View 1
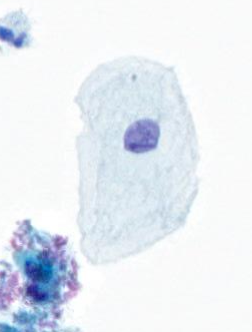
Cervical cytology, Papanicolaou stain.
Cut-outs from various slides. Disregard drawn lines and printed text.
Finding: intermediate squamous cell(s)
Category: normal cellular component
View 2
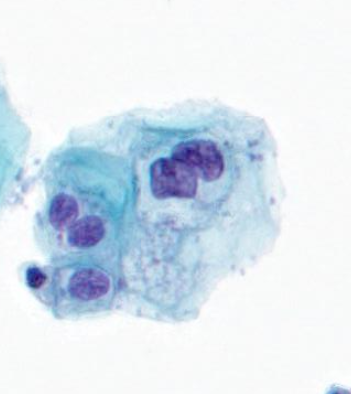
Finding: LSIL
Category: epithelial cell abnormality, squamous
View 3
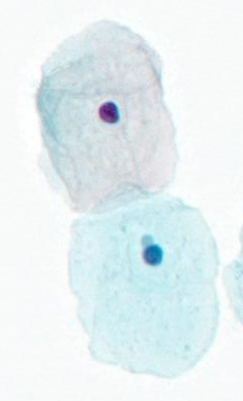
Finding: superficial squamous cell(s)
Category: normal cellular component
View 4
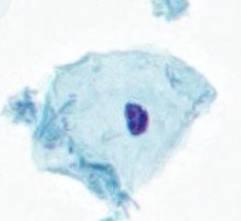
Finding: superficial squamous cell(s)
Category: normal cellular component
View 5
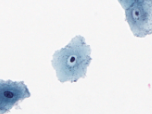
Finding: squamous cell(s) with a perinuclear halo